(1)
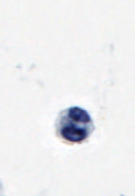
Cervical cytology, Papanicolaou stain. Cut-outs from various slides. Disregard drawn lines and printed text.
Finding: polymorphonuclear neutrophil(s)
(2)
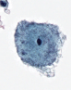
Finding: Gardnerella vaginalis
Category: organism
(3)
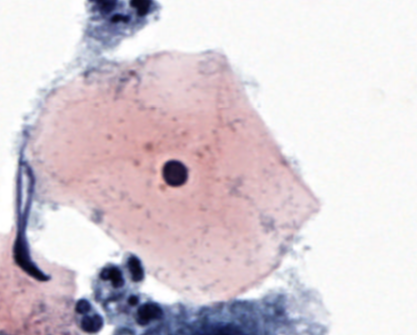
Finding: superficial squamous cell(s)
Category: normal cellular component
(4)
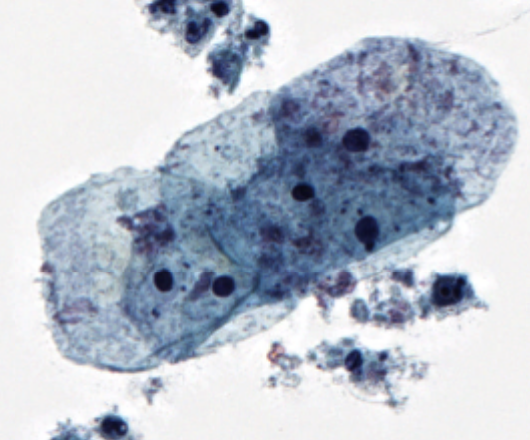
Finding: superficial squamous cell(s)
Category: normal cellular component